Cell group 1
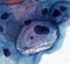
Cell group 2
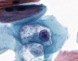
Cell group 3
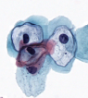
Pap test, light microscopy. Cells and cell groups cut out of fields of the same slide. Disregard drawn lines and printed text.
{"cell_group_1": "LSIL", "cell_group_2": "LSIL", "cell_group_3": "LSIL"}